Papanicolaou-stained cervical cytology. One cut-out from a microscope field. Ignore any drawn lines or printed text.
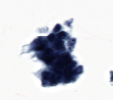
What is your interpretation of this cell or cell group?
Read as atypical endocervical cells, favor neoplastic.